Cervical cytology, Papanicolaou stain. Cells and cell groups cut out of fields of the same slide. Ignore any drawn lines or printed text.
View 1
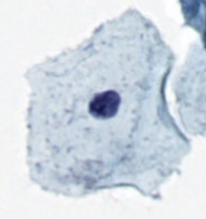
Read as superficial squamous cell(s).
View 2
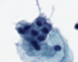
Interpretation: endocervical glandular cell(s).
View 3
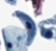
Seen here: squamous metaplasia (category: non-neoplastic finding).
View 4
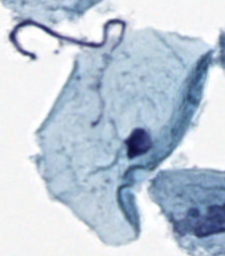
Superficial squamous cell(s).
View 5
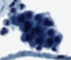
Seen here: parabasal cell(s) (category: normal cellular component).
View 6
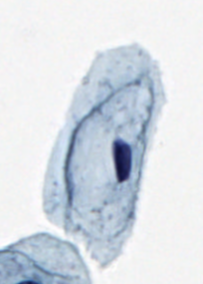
The finding here is superficial squamous cell(s).